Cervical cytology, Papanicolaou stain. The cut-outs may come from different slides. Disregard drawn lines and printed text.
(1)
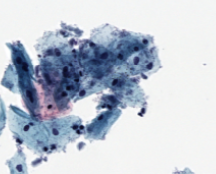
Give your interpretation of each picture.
Gardnerella vaginalis (shift in flora suggestive of bacterial vaginosis).
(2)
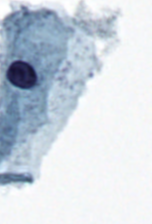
The finding here is intermediate squamous cell(s).
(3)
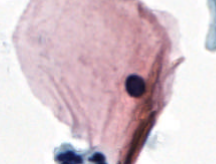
Superficial squamous cell(s). Category: normal cellular component.
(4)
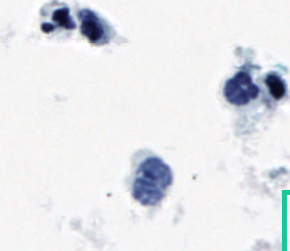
Interpretation: polymorphonuclear neutrophil(s).
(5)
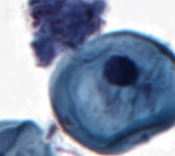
Interpretation: atypical squamous cells of undetermined significance (ASC-US).
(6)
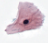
Read as superficial squamous cell(s).
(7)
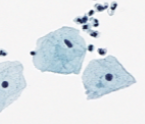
Intermediate squamous cell(s).
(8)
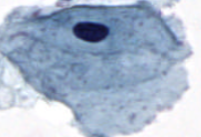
The finding here is intermediate squamous cell(s).